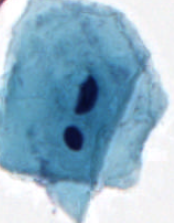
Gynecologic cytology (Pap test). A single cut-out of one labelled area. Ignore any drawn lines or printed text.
Finding: intermediate squamous cell(s)
Category: normal cellular component